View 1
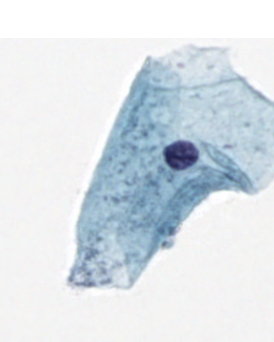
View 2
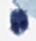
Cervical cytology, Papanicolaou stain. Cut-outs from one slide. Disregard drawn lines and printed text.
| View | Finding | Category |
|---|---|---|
| 1 | intermediate squamous cell(s) | normal cellular component |
| 2 | endocervical glandular cell(s) | normal cellular component |